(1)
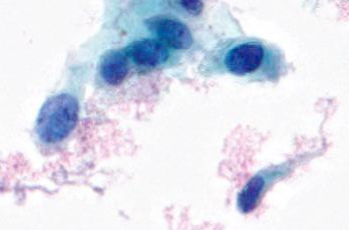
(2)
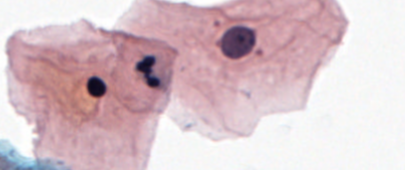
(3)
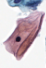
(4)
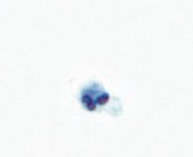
Papanicolaou-stained cervical cytology.
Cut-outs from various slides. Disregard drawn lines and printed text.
Image 1: HSIL
Image 2: superficial squamous cell(s)
Image 3: superficial squamous cell(s)
Image 4: polymorphonuclear neutrophil(s)